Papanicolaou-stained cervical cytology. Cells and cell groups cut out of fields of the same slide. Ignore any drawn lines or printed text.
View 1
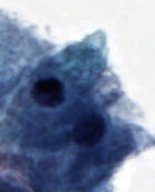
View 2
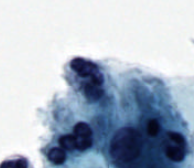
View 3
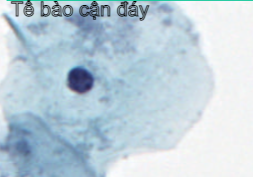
View 1: intermediate squamous cell(s)
View 2: intermediate squamous cell(s)
View 3: superficial squamous cell(s)